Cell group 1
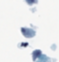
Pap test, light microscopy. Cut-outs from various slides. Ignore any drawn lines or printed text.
Interpretation: Trichomonas vaginalis.
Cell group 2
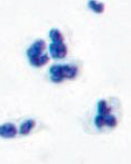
Read as polymorphonuclear neutrophil(s).
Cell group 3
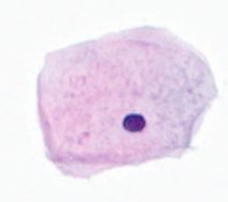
Interpretation: superficial squamous cell(s).
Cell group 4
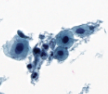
Parabasal cell(s).